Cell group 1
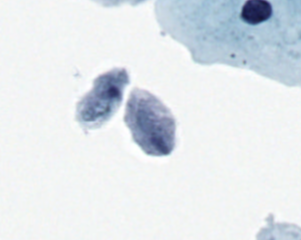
Papanicolaou-stained cervical cytology.
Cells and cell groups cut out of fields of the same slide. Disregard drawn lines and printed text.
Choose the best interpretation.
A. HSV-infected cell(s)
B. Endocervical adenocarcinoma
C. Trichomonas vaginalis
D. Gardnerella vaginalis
C. Trichomonas vaginalis
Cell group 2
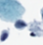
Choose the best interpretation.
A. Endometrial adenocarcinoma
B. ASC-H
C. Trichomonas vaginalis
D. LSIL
C. Trichomonas vaginalis
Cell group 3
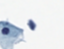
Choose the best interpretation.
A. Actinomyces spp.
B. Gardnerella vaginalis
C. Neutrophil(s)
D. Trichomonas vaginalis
D. Trichomonas vaginalis